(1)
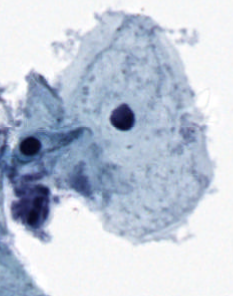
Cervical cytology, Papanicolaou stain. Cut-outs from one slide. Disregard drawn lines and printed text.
Finding: intermediate squamous cell(s)
Category: normal cellular component
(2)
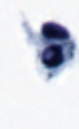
Finding: polymorphonuclear neutrophil(s)
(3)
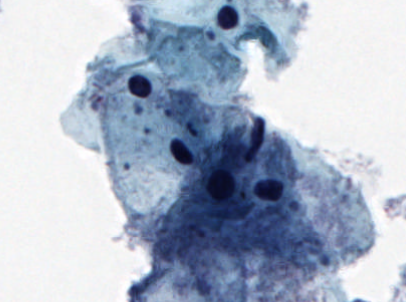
Finding: Gardnerella vaginalis
Category: organism
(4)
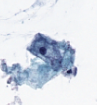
Finding: Gardnerella vaginalis
Category: organism
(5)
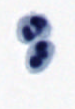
Finding: polymorphonuclear neutrophil(s)